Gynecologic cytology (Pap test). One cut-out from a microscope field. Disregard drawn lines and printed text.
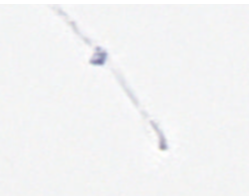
The finding here is Candida spp.